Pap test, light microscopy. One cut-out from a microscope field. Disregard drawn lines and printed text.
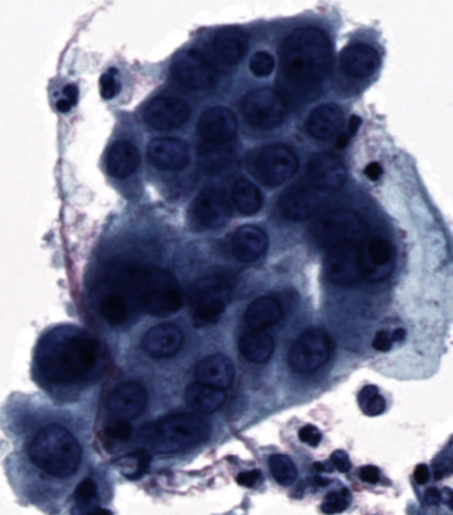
{"finding": "HSIL", "category": "epithelial cell abnormality, squamous"}